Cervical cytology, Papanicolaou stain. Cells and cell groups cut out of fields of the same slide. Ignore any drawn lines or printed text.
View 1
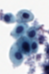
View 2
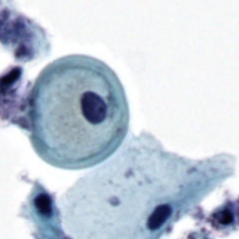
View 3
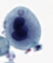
View 1: atypical squamous cells, cannot exclude HSIL (ASC-H)
View 2: parabasal cell(s)
View 3: high-grade squamous intraepithelial lesion (HSIL)